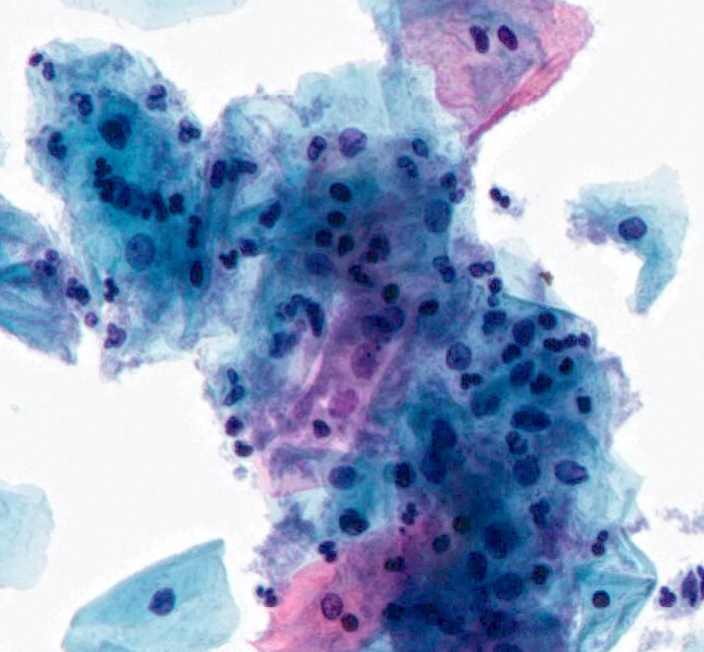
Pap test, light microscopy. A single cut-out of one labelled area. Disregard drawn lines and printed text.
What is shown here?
Seen here: Gardnerella vaginalis (category: organism).